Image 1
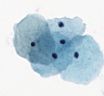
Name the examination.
Pap test, light microscopy.
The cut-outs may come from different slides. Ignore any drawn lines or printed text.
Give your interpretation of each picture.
Superficial squamous cell(s). Category: normal cellular component.
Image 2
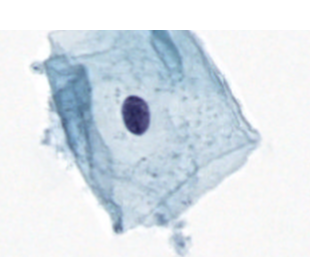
Intermediate squamous cell(s). Category: normal cellular component.
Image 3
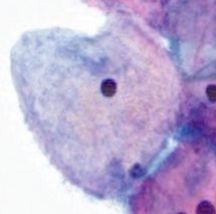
The finding here is superficial squamous cell(s).
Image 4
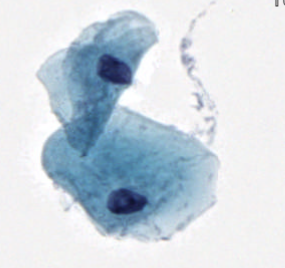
Intermediate squamous cell(s). Category: normal cellular component.
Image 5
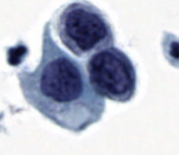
High-grade squamous intraepithelial lesion (HSIL). Category: epithelial cell abnormality, squamous.